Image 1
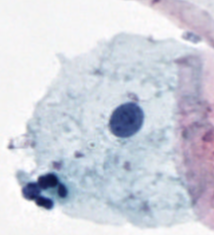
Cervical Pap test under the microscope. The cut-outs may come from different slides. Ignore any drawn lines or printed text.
{"finding": "intermediate squamous cell(s)", "category": "normal cellular component"}
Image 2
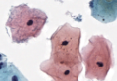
{"finding": "superficial squamous cell(s)", "category": "normal cellular component"}
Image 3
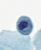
{"finding": "parabasal cell(s)", "category": "normal cellular component"}
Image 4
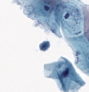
{"finding": "Trichomonas vaginalis", "category": "organism"}